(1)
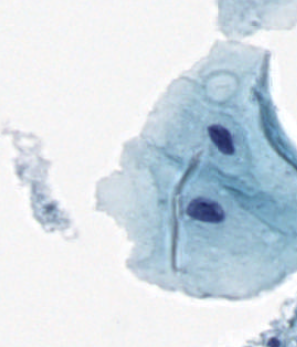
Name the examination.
Cervical cytology, Papanicolaou stain.
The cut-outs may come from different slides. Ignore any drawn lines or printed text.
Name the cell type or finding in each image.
This shows intermediate squamous cell(s).
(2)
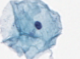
Intermediate squamous cell(s). Category: normal cellular component.
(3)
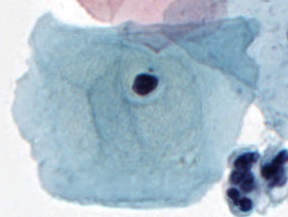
Read as intermediate squamous cell(s).
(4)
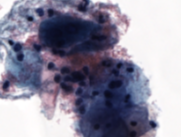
The finding here is Gardnerella vaginalis (shift in flora suggestive of bacterial vaginosis).